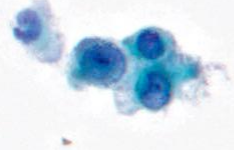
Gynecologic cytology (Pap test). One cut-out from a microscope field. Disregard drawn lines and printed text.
{"finding": "HSIL", "category": "epithelial cell abnormality, squamous"}